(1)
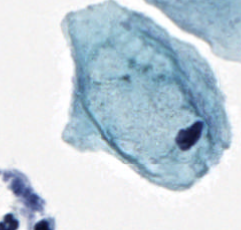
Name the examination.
Papanicolaou-stained cervical cytology.
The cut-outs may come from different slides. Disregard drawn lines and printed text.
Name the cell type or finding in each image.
This shows superficial squamous cell(s).
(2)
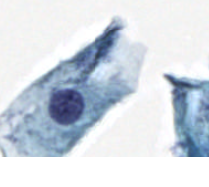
Read as intermediate squamous cell(s).
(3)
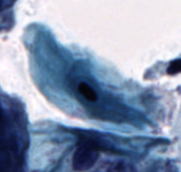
Read as intermediate squamous cell(s).
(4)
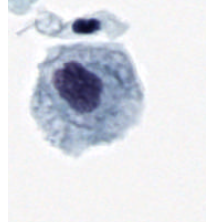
ASC-H.
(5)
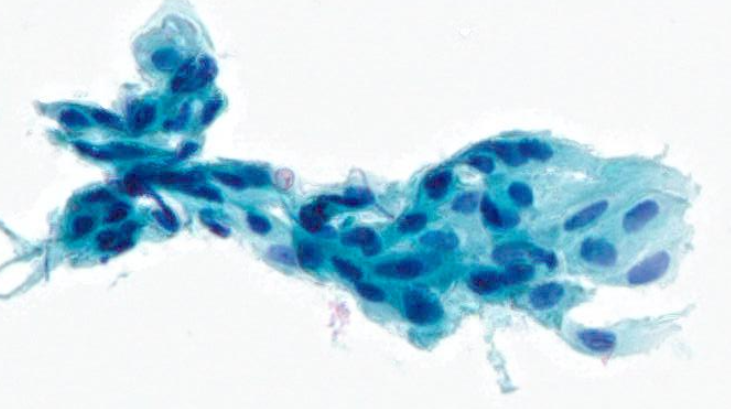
Squamous metaplasia.